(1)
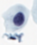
Cervical Pap test under the microscope.
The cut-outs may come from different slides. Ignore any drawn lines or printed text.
Read as high-grade squamous intraepithelial lesion (HSIL).
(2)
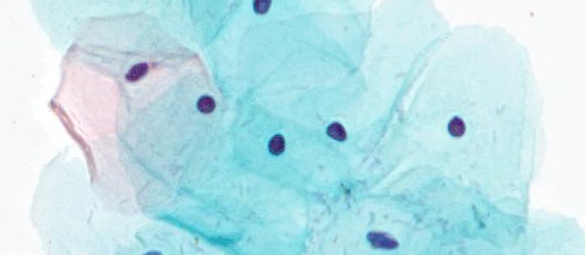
Superficial squamous cell(s). Category: normal cellular component.